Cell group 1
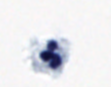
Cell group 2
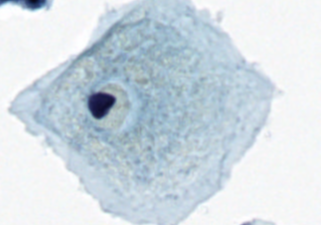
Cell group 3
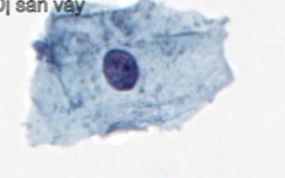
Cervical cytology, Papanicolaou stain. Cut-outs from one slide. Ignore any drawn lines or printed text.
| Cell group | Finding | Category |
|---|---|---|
| 1 | neutrophil(s) | - |
| 2 | superficial squamous cell(s) | normal cellular component |
| 3 | intermediate squamous cell(s) | normal cellular component |